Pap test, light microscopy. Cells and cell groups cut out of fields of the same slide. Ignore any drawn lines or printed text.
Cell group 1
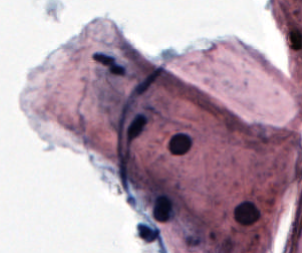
Superficial squamous cell(s). Category: normal cellular component.
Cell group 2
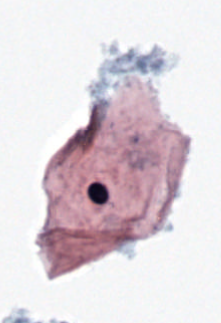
Superficial squamous cell(s). Category: normal cellular component.
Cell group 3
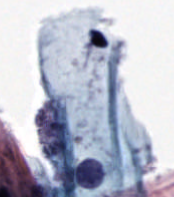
The finding here is intermediate squamous cell(s).
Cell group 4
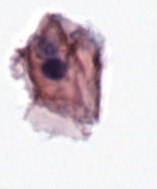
Superficial squamous cell(s). Category: normal cellular component.
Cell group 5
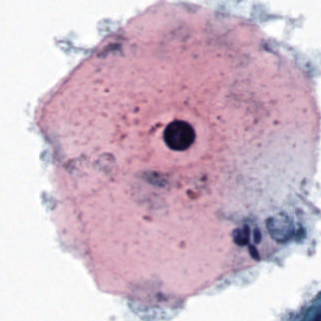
The finding here is superficial squamous cell(s).
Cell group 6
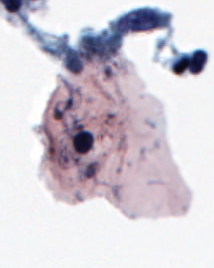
Read as superficial squamous cell(s).
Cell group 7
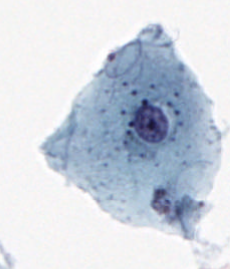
Seen here: intermediate squamous cell(s) (category: normal cellular component).
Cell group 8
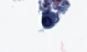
Endocervical glandular cell(s).